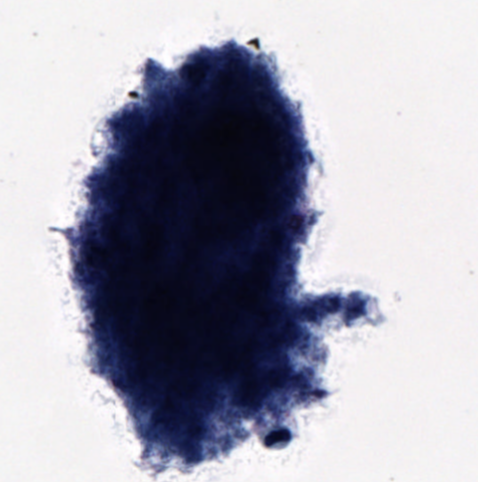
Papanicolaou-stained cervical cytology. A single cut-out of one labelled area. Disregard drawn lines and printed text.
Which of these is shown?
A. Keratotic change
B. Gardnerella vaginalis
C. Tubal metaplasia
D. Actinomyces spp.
D. Actinomyces spp.